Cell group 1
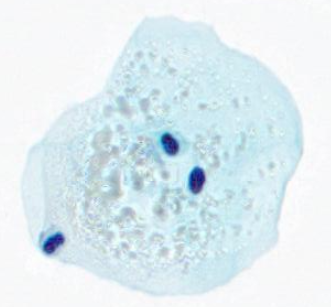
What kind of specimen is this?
Cervical Pap test under the microscope.
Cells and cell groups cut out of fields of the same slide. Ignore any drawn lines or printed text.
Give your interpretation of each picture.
Superficial squamous cell(s).
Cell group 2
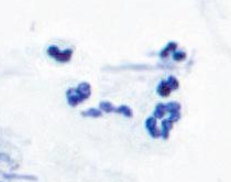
Read as neutrophil(s).
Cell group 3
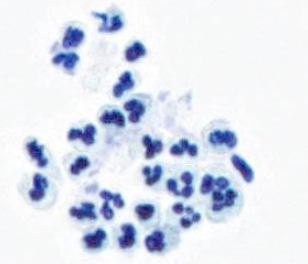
Read as neutrophil(s).
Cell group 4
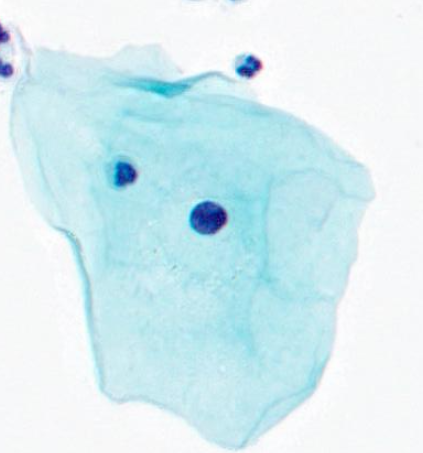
The finding here is superficial squamous cell(s).
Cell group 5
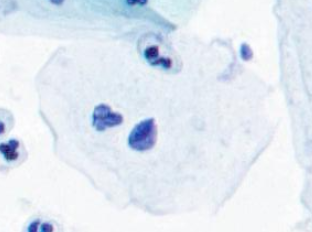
Read as intermediate squamous cell(s).
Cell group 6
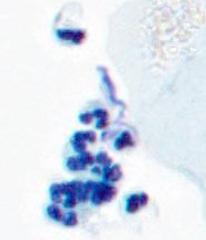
Read as neutrophil(s).